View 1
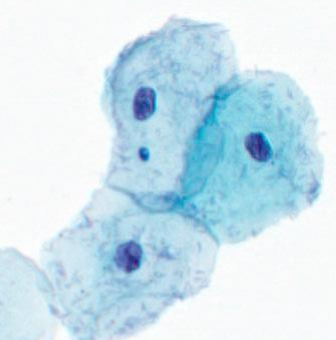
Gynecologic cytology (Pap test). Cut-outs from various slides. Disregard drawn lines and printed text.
The finding here is intermediate squamous cell(s).
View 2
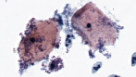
Interpretation: superficial squamous cell(s).
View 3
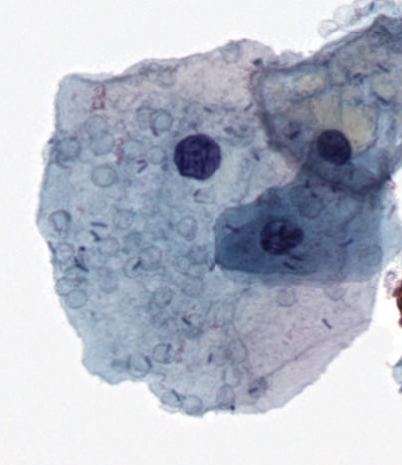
Interpretation: intermediate squamous cell(s).
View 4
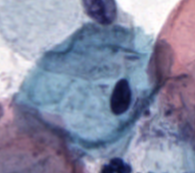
Seen here: intermediate squamous cell(s) (category: normal cellular component).
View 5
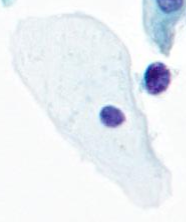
Interpretation: intermediate squamous cell(s).